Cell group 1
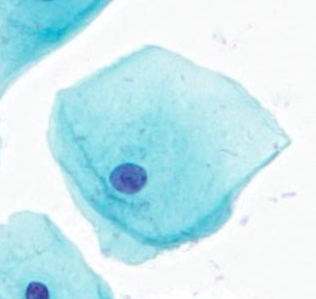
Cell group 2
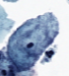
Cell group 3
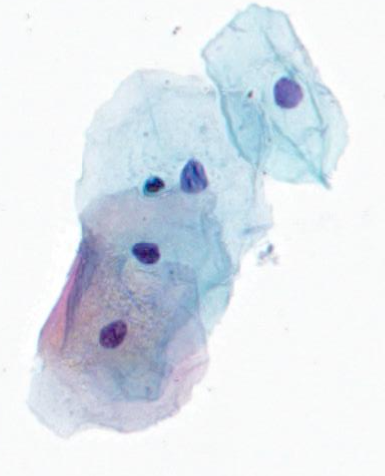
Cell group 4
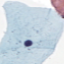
Cervical Pap test under the microscope.
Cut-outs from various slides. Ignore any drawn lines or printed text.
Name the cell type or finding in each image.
Cell group 1: intermediate squamous cell(s)
Cell group 2: shift in flora suggestive of bacterial vaginosis
Cell group 3: intermediate squamous cell(s)
Cell group 4: superficial squamous cell(s)